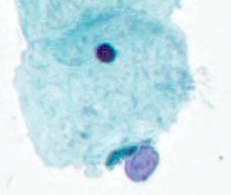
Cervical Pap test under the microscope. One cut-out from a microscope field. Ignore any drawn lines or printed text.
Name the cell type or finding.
The finding here is superficial squamous cell(s).